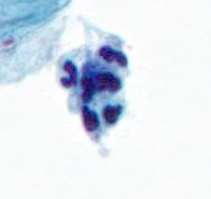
Cervical Pap test under the microscope.
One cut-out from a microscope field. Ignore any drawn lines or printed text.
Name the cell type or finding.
Read as neutrophil(s).